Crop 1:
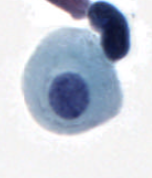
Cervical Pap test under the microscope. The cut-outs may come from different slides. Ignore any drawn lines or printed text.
This shows parabasal cell(s).
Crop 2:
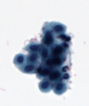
Interpretation: parabasal cell(s).
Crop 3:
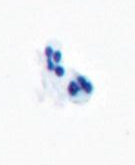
Read as neutrophil(s).
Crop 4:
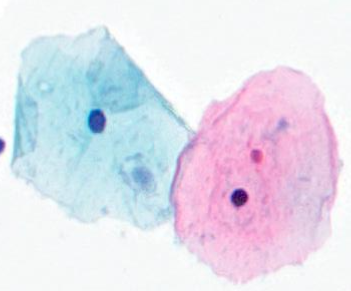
Superficial squamous cell(s). Category: normal cellular component.
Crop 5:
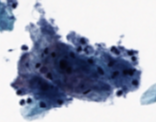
Read as Gardnerella vaginalis.
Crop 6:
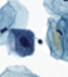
Interpretation: atypical squamous cells of undetermined significance (ASC-US).
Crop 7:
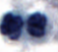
This shows lymphocyte(s).
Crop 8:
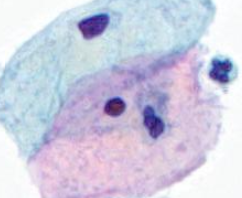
Seen here: superficial squamous cell(s) (category: normal cellular component).